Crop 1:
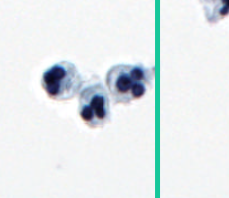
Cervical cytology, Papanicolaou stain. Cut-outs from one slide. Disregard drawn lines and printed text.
Finding: neutrophil(s)
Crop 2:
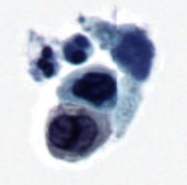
Finding: HSIL
Category: epithelial cell abnormality, squamous
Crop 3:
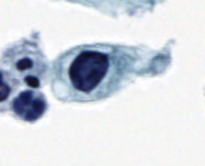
Finding: atypical squamous cells, cannot exclude HSIL (ASC-H)
Category: epithelial cell abnormality, squamous
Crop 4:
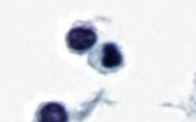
Finding: neutrophil(s)